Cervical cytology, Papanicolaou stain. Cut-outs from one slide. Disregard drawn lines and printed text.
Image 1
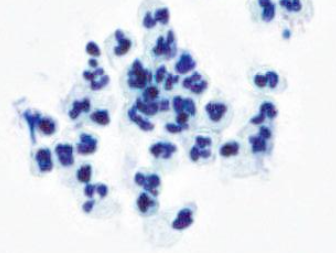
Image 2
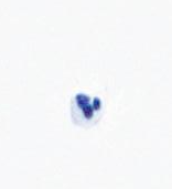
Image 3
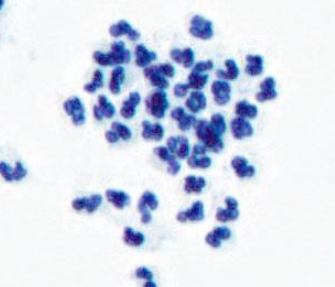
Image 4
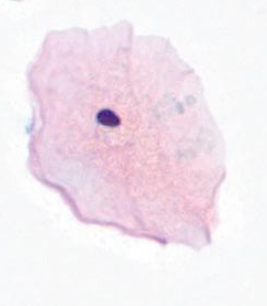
Image 1: polymorphonuclear neutrophil(s)
Image 2: polymorphonuclear neutrophil(s)
Image 3: polymorphonuclear neutrophil(s)
Image 4: superficial squamous cell(s)